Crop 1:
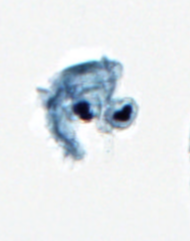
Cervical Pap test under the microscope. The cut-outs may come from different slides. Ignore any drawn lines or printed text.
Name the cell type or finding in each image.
Neutrophil(s).
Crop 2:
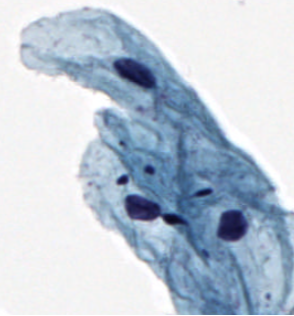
Intermediate squamous cell(s). Category: normal cellular component.
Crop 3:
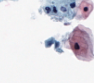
Trichomonas vaginalis. Category: organism.
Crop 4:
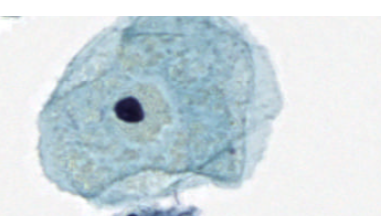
Interpretation: intermediate squamous cell(s).